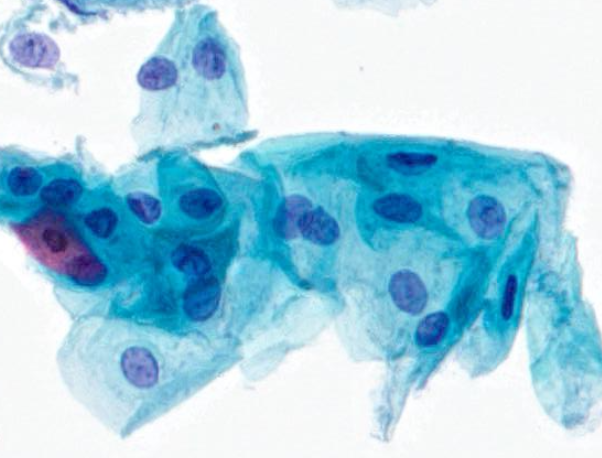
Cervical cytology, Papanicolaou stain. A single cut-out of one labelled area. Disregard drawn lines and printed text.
ASC-US. Category: epithelial cell abnormality, squamous.